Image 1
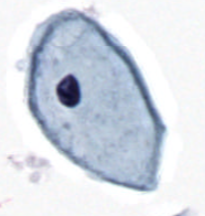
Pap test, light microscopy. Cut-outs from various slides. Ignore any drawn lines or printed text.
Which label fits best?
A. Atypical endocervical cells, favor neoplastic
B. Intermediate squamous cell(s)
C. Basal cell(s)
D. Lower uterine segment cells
B. Intermediate squamous cell(s)
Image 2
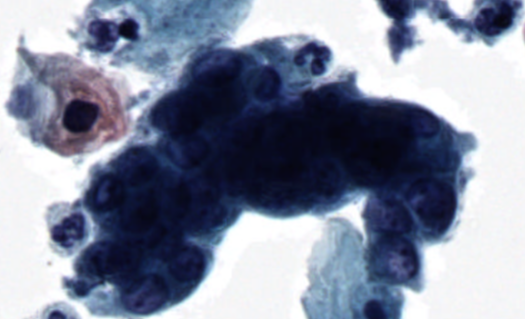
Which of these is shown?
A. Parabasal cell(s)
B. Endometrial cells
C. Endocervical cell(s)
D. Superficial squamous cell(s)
C. Endocervical cell(s)
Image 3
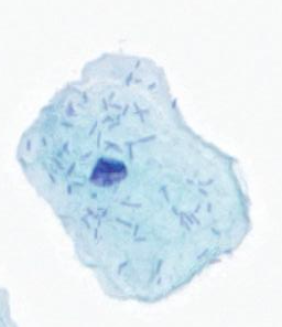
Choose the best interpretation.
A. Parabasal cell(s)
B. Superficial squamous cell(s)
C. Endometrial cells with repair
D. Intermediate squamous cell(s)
D. Intermediate squamous cell(s)